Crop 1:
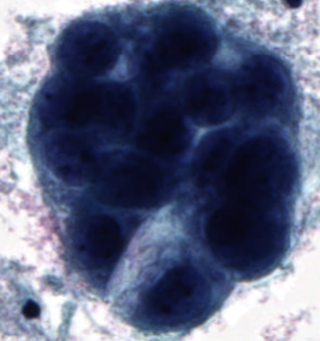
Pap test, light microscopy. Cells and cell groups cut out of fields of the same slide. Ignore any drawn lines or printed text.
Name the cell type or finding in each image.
Adenocarcinoma, NOS. Category: epithelial cell abnormality, glandular.
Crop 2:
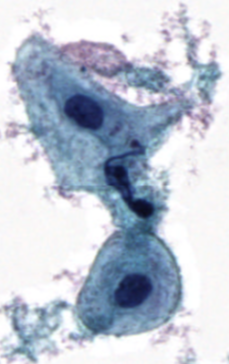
Read as parabasal cell(s).
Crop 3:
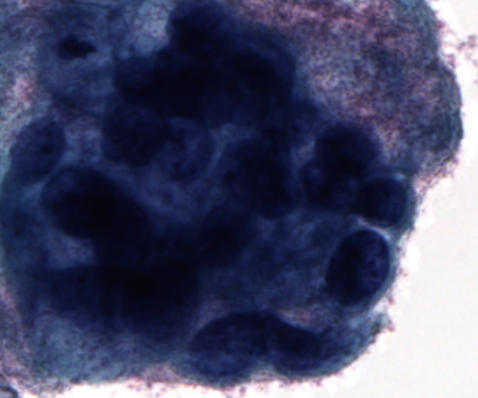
Interpretation: adenocarcinoma, NOS.
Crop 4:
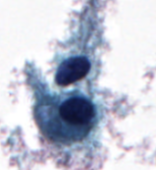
Adenocarcinoma, NOS.
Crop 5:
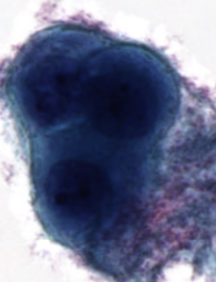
Seen here: adenocarcinoma, NOS (category: epithelial cell abnormality, glandular).